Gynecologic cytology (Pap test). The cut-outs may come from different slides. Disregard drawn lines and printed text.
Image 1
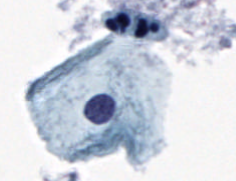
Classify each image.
Seen here: intermediate squamous cell(s) (category: normal cellular component).
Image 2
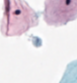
Interpretation: Trichomonas vaginalis.
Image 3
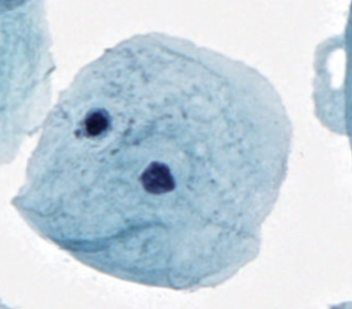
Seen here: intermediate squamous cell(s) (category: normal cellular component).